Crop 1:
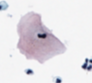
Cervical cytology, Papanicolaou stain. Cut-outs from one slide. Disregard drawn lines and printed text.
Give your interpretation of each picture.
Read as superficial squamous cell(s).
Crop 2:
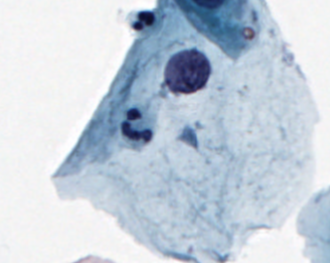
Interpretation: intermediate squamous cell(s).
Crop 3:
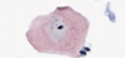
Seen here: superficial squamous cell(s) (category: normal cellular component).
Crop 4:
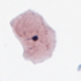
Read as superficial squamous cell(s).
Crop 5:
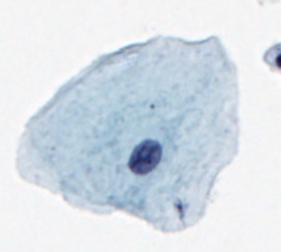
Read as intermediate squamous cell(s).
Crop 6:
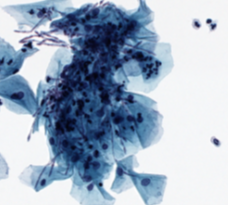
Candida spp. Category: organism.
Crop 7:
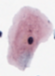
This shows superficial squamous cell(s).
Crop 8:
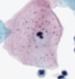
Seen here: superficial squamous cell(s) (category: normal cellular component).